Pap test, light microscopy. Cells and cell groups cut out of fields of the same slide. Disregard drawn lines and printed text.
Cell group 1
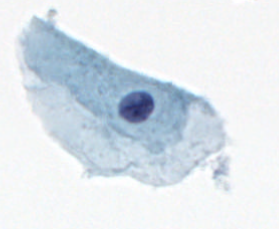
Interpretation: intermediate squamous cell(s).
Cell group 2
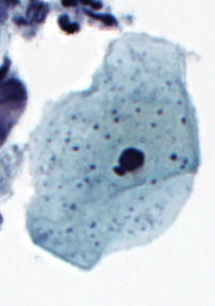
This shows superficial squamous cell(s).
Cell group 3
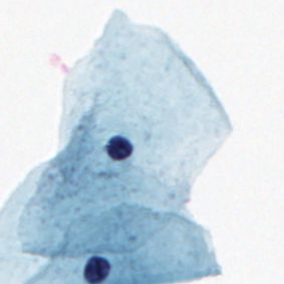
Interpretation: superficial squamous cell(s).